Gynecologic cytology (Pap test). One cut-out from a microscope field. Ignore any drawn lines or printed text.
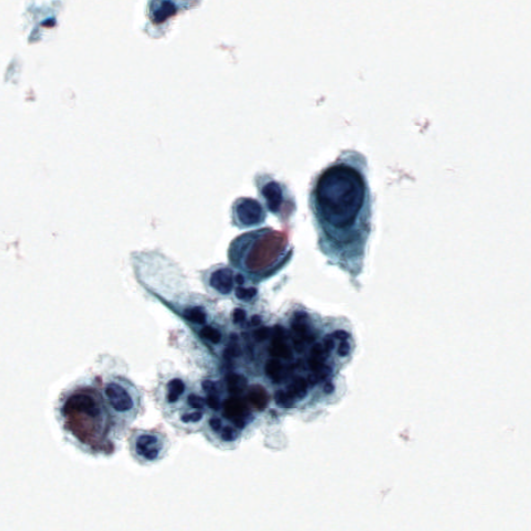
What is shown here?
Squamous cell carcinoma (SCC). Category: epithelial cell abnormality, squamous.